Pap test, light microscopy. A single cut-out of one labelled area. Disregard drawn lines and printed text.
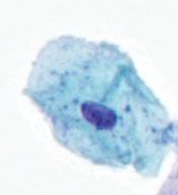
Intermediate squamous cell(s). Category: normal cellular component.